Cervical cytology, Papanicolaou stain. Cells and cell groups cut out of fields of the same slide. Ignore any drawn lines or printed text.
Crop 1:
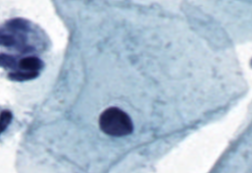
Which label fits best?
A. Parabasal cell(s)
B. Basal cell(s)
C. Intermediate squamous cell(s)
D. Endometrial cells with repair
C. Intermediate squamous cell(s)
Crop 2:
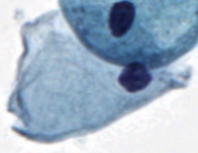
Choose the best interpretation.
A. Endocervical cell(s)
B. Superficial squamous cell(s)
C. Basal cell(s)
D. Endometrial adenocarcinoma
B. Superficial squamous cell(s)
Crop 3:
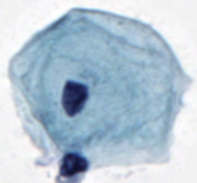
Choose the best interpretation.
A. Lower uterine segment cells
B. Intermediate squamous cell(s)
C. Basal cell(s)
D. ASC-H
B. Intermediate squamous cell(s)